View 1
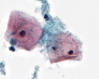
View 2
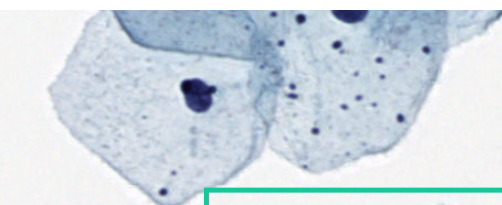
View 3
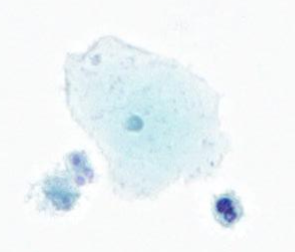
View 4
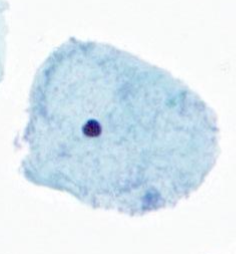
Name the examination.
Cervical Pap test under the microscope.
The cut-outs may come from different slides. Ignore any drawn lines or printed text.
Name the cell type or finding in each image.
View 1: superficial squamous cell(s)
View 2: intermediate squamous cell(s)
View 3: Trichomonas vaginalis
View 4: intermediate squamous cell(s)